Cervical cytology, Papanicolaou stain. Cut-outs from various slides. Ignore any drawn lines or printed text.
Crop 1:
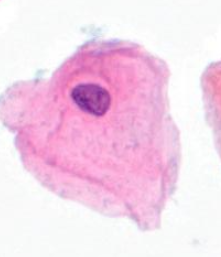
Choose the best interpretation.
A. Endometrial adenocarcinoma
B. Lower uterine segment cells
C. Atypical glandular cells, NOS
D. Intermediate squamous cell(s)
D. Intermediate squamous cell(s)
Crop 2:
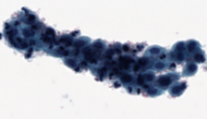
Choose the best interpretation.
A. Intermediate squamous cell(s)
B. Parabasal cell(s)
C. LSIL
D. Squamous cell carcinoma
B. Parabasal cell(s)
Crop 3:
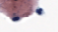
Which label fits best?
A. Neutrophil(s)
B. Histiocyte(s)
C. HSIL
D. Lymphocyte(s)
A. Neutrophil(s)